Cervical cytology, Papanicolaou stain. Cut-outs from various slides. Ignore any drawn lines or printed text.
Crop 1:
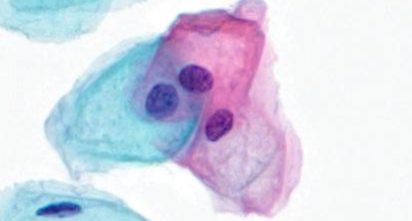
Finding: atypical squamous cells of undetermined significance (ASC-US)
Category: epithelial cell abnormality, squamous
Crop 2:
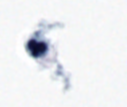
Finding: polymorphonuclear neutrophil(s)
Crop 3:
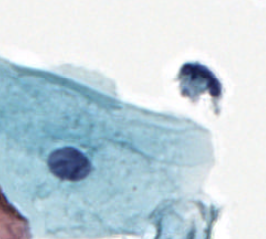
Finding: intermediate squamous cell(s)
Category: normal cellular component
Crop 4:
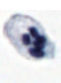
Finding: polymorphonuclear neutrophil(s)
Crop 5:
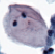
Finding: superficial squamous cell(s)
Category: normal cellular component
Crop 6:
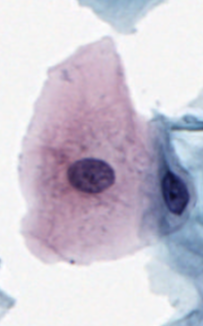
Finding: intermediate squamous cell(s)
Category: normal cellular component